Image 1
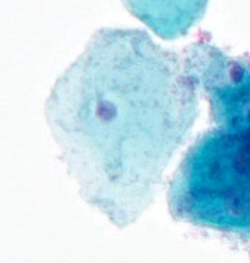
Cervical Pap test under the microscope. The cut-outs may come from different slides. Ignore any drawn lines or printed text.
Superficial squamous cell(s).
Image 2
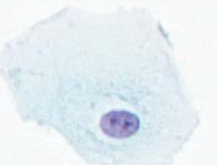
Read as intermediate squamous cell(s).
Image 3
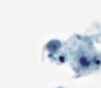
The finding here is Trichomonas vaginalis.
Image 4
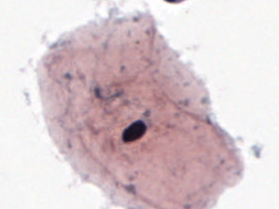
Superficial squamous cell(s). Category: normal cellular component.
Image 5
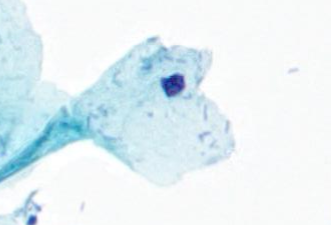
Superficial squamous cell(s). Category: normal cellular component.